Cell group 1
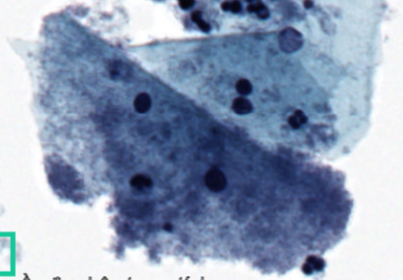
Pap test, light microscopy.
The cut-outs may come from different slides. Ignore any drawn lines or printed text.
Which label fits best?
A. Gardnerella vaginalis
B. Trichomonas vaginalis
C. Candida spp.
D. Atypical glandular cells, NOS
A. Gardnerella vaginalis
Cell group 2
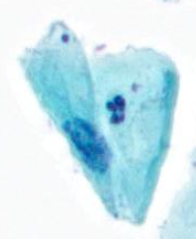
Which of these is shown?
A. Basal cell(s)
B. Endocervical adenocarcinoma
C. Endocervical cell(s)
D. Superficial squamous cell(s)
D. Superficial squamous cell(s)
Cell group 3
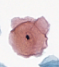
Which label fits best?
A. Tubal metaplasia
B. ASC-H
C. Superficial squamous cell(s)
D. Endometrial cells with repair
C. Superficial squamous cell(s)